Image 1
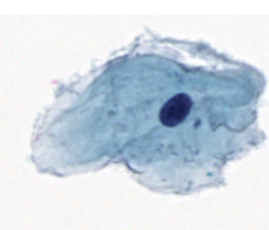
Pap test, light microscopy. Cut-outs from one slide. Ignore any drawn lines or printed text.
The finding here is intermediate squamous cell(s).
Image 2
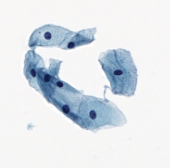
Intermediate squamous cell(s). Category: normal cellular component.